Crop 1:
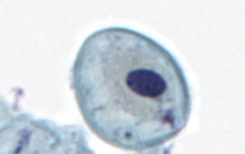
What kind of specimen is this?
Papanicolaou-stained cervical cytology.
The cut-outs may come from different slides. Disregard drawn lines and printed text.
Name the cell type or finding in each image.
Seen here: parabasal cell(s) (category: normal cellular component).
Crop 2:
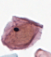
This shows superficial squamous cell(s).
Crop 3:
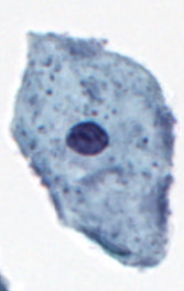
Read as intermediate squamous cell(s).
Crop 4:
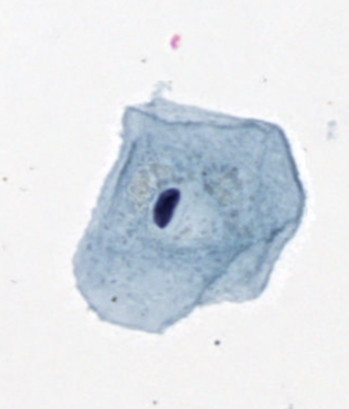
Read as superficial squamous cell(s).
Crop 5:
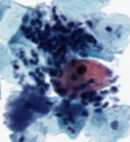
Interpretation: shift in flora suggestive of bacterial vaginosis.
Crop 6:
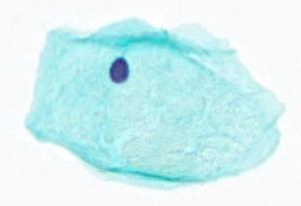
Superficial squamous cell(s).